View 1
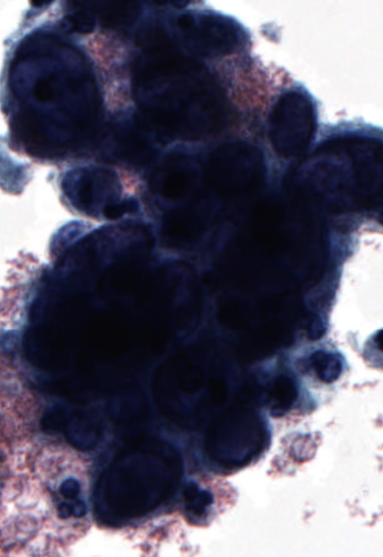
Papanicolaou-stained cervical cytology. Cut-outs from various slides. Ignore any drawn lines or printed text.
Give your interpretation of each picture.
HSV-infected cell(s).
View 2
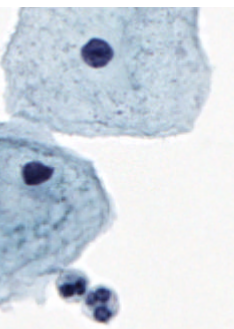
The finding here is superficial squamous cell(s).
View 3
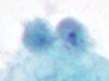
Read as Trichomonas vaginalis.
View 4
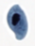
Atypical squamous cells, cannot exclude HSIL (ASC-H).